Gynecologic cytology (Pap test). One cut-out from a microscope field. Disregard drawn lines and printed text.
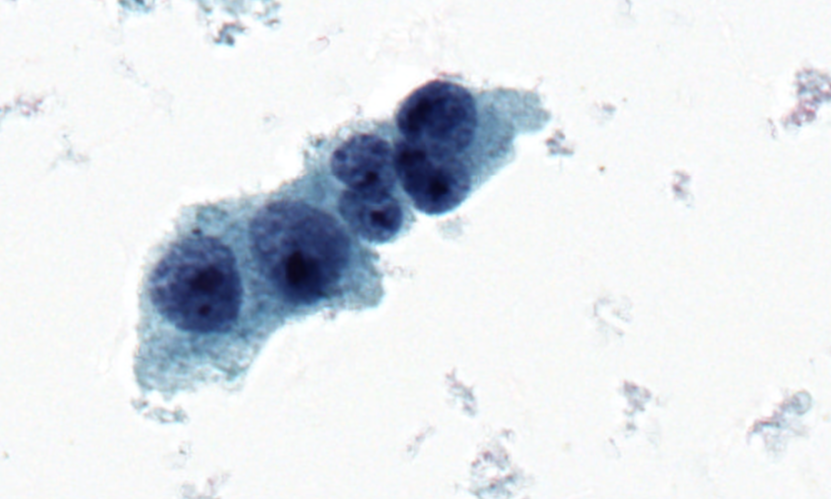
The finding here is atypical endocervical cells, not otherwise specified.